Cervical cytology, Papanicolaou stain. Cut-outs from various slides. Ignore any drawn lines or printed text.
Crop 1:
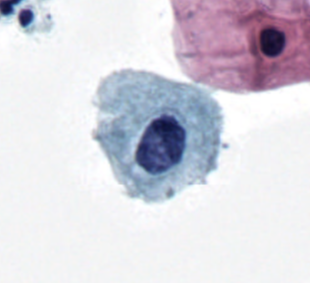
Finding: parabasal cell(s)
Category: normal cellular component
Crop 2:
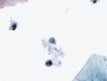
Finding: Trichomonas vaginalis
Category: organism
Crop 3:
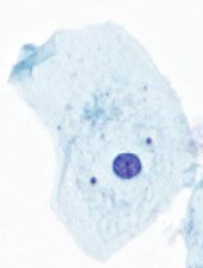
Finding: intermediate squamous cell(s)
Category: normal cellular component
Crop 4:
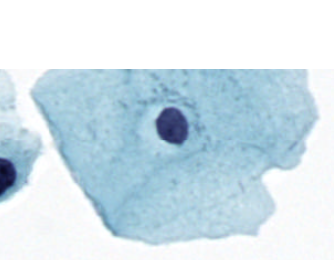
Finding: intermediate squamous cell(s)
Category: normal cellular component
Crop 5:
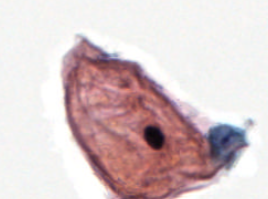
Finding: superficial squamous cell(s)
Category: normal cellular component